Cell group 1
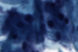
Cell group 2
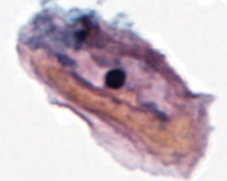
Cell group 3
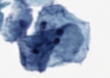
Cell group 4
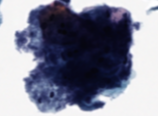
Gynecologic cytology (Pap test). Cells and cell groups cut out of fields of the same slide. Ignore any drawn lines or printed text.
Cell group 1: Gardnerella vaginalis (shift in flora suggestive of bacterial vaginosis)
Cell group 2: superficial squamous cell(s)
Cell group 3: Gardnerella vaginalis (shift in flora suggestive of bacterial vaginosis)
Cell group 4: Gardnerella vaginalis (shift in flora suggestive of bacterial vaginosis)